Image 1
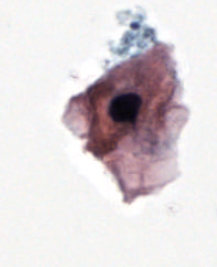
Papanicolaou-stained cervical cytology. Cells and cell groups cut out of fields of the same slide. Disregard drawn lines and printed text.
Interpretation: superficial squamous cell(s).
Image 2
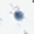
Interpretation: Trichomonas vaginalis.
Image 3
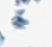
Read as Trichomonas vaginalis.